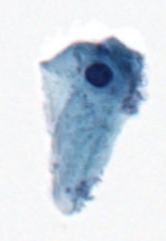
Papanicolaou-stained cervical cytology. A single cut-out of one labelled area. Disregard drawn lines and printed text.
Seen here: intermediate squamous cell(s) (category: normal cellular component).